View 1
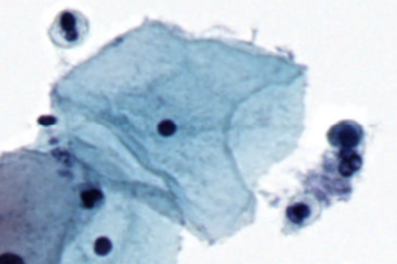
Cervical cytology, Papanicolaou stain.
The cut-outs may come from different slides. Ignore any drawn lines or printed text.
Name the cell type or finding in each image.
Superficial squamous cell(s).
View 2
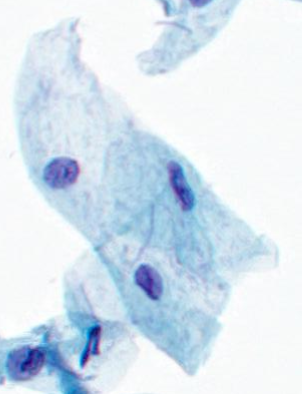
Atypical squamous cells of undetermined significance (ASC-US).
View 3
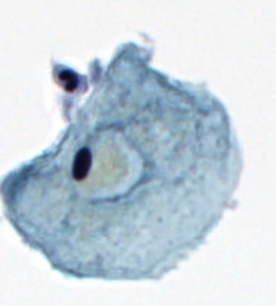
Superficial squamous cell(s).
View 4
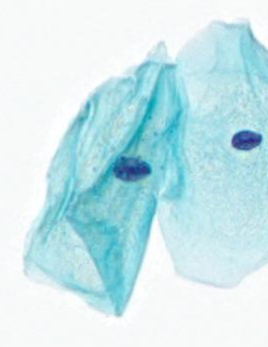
The finding here is intermediate squamous cell(s).
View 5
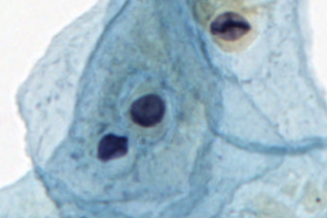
Read as intermediate squamous cell(s).
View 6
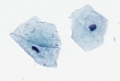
This shows superficial squamous cell(s).
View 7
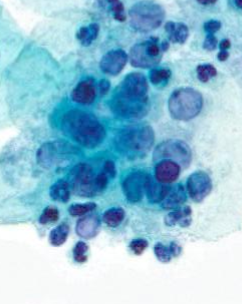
Endocervical cell(s).
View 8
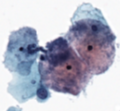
Read as Gardnerella vaginalis.